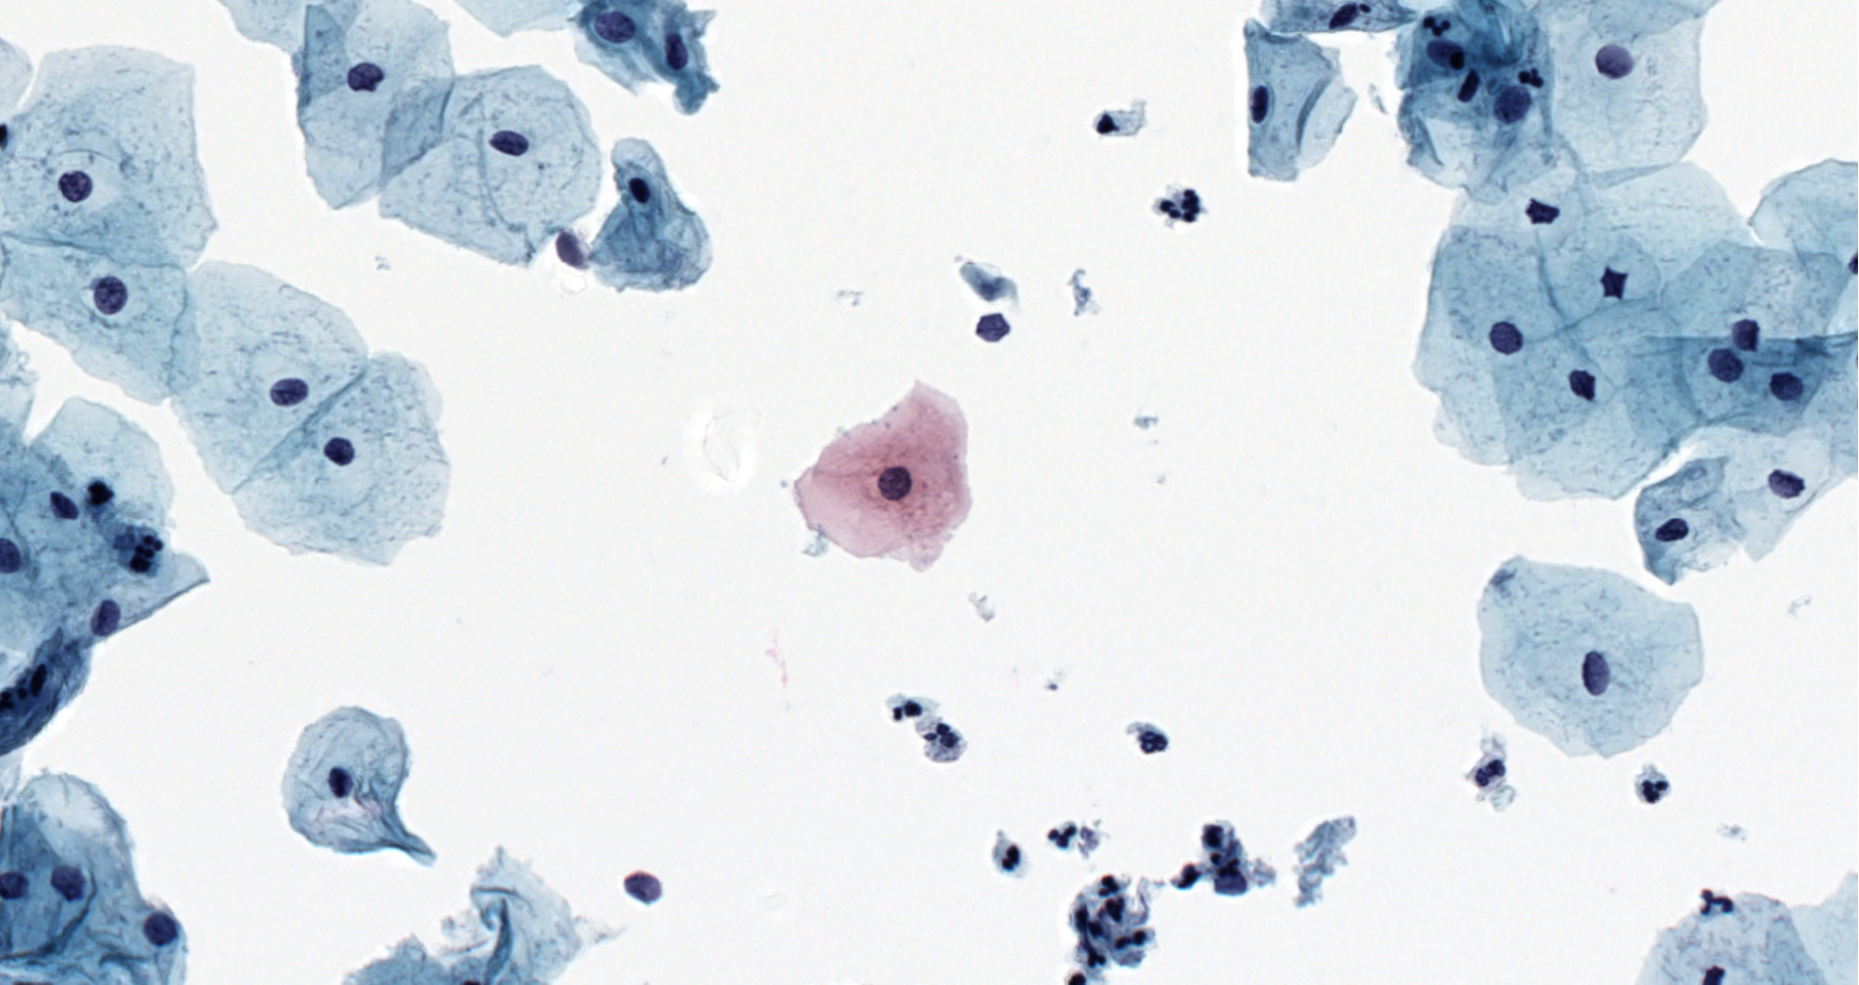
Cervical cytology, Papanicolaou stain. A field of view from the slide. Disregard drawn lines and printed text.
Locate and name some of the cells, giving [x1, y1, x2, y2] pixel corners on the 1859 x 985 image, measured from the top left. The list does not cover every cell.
Intermediate squamous cell(s) at [0, 26, 214, 271]
Intermediate squamous cell(s) at [0, 225, 221, 413]
Intermediate squamous cell(s) at [133, 242, 400, 478]
Intermediate squamous cell(s) at [161, 223, 476, 586]
Superficial squamous cell(s) at [244, 671, 483, 874]
Superficial squamous cell(s) at [264, 17, 714, 282]
Superficial squamous cell(s) at [804, 411, 1007, 572]
Polymorphonuclear neutrophil(s) at [871, 649, 1004, 814]
Polymorphonuclear neutrophil(s) at [880, 686, 1003, 764]
Polymorphonuclear neutrophil(s) at [996, 799, 1284, 985]
Polymorphonuclear neutrophil(s) at [1092, 94, 1160, 164]
Polymorphonuclear neutrophil(s) at [1148, 172, 1222, 235]
Intermediate squamous cell(s) at [1415, 210, 1627, 474]
Polymorphonuclear neutrophil(s) at [1459, 740, 1536, 815]
Intermediate squamous cell(s) at [1462, 513, 1726, 771]
Intermediate squamous cell(s) at [1516, 0, 1747, 194]